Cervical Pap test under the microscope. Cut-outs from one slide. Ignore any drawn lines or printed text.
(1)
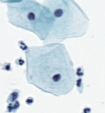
Interpretation: intermediate squamous cell(s).
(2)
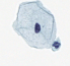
Intermediate squamous cell(s).
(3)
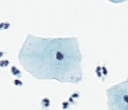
The finding here is intermediate squamous cell(s).
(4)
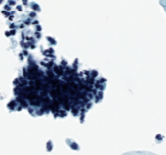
This shows polymorphonuclear neutrophil(s).
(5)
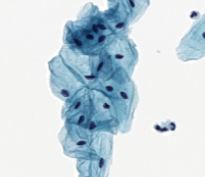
Intermediate squamous cell(s). Category: normal cellular component.
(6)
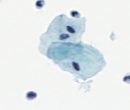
Intermediate squamous cell(s). Category: normal cellular component.